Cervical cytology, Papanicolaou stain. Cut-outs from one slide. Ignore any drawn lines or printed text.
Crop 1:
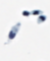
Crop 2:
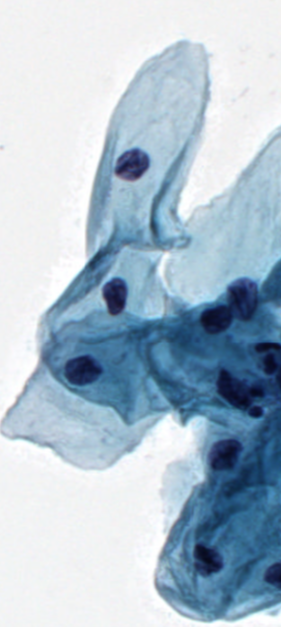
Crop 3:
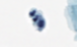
Crop 1: endocervical glandular cell(s)
Crop 2: intermediate squamous cell(s)
Crop 3: endocervical glandular cell(s)